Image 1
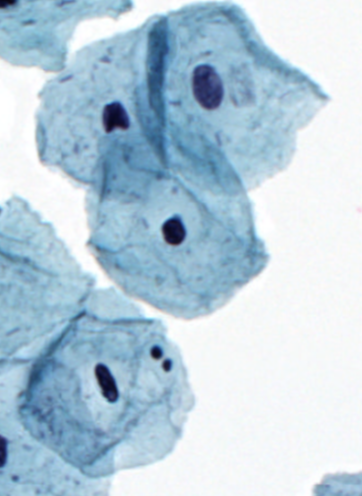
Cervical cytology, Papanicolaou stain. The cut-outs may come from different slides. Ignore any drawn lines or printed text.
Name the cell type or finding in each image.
Interpretation: intermediate squamous cell(s).
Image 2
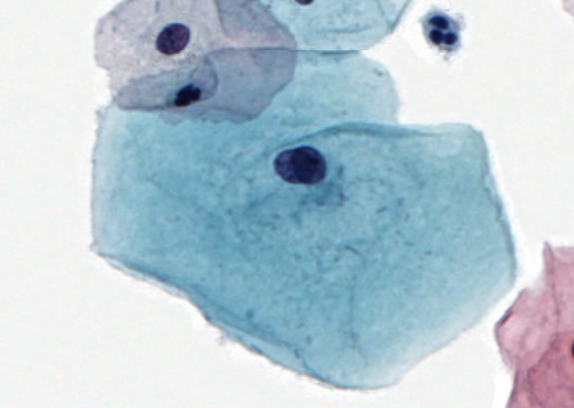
Interpretation: intermediate squamous cell(s).
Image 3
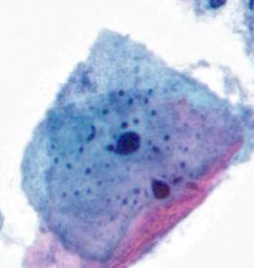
Gardnerella vaginalis. Category: organism.